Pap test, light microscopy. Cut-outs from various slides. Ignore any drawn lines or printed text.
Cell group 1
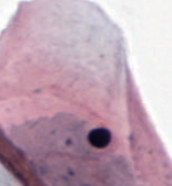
Read as superficial squamous cell(s).
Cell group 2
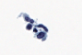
The finding here is neutrophil(s).
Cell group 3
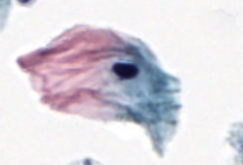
Superficial squamous cell(s).
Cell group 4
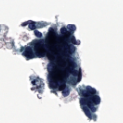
Seen here: high-grade squamous intraepithelial lesion (HSIL) (category: epithelial cell abnormality, squamous).